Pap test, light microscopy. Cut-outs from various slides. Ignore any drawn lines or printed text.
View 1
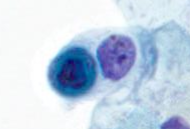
Read as low-grade squamous intraepithelial lesion (LSIL).
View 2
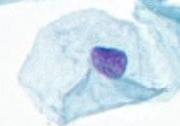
ASC-US. Category: epithelial cell abnormality, squamous.
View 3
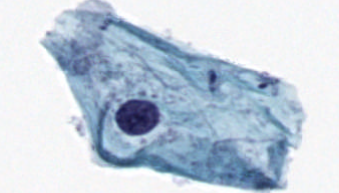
The finding here is intermediate squamous cell(s).
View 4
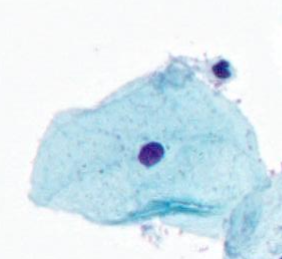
Intermediate squamous cell(s).